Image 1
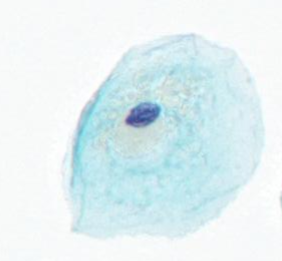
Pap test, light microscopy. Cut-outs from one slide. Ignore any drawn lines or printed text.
This shows intermediate squamous cell(s).
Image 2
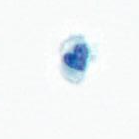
The finding here is polymorphonuclear neutrophil(s).
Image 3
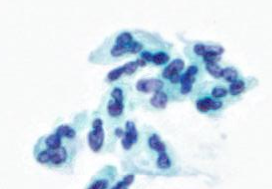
The finding here is polymorphonuclear neutrophil(s).
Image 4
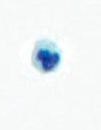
Read as polymorphonuclear neutrophil(s).
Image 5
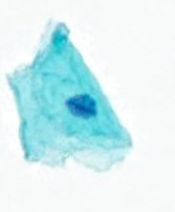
This shows intermediate squamous cell(s).
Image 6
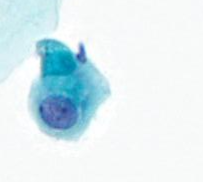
The finding here is squamous metaplasia.